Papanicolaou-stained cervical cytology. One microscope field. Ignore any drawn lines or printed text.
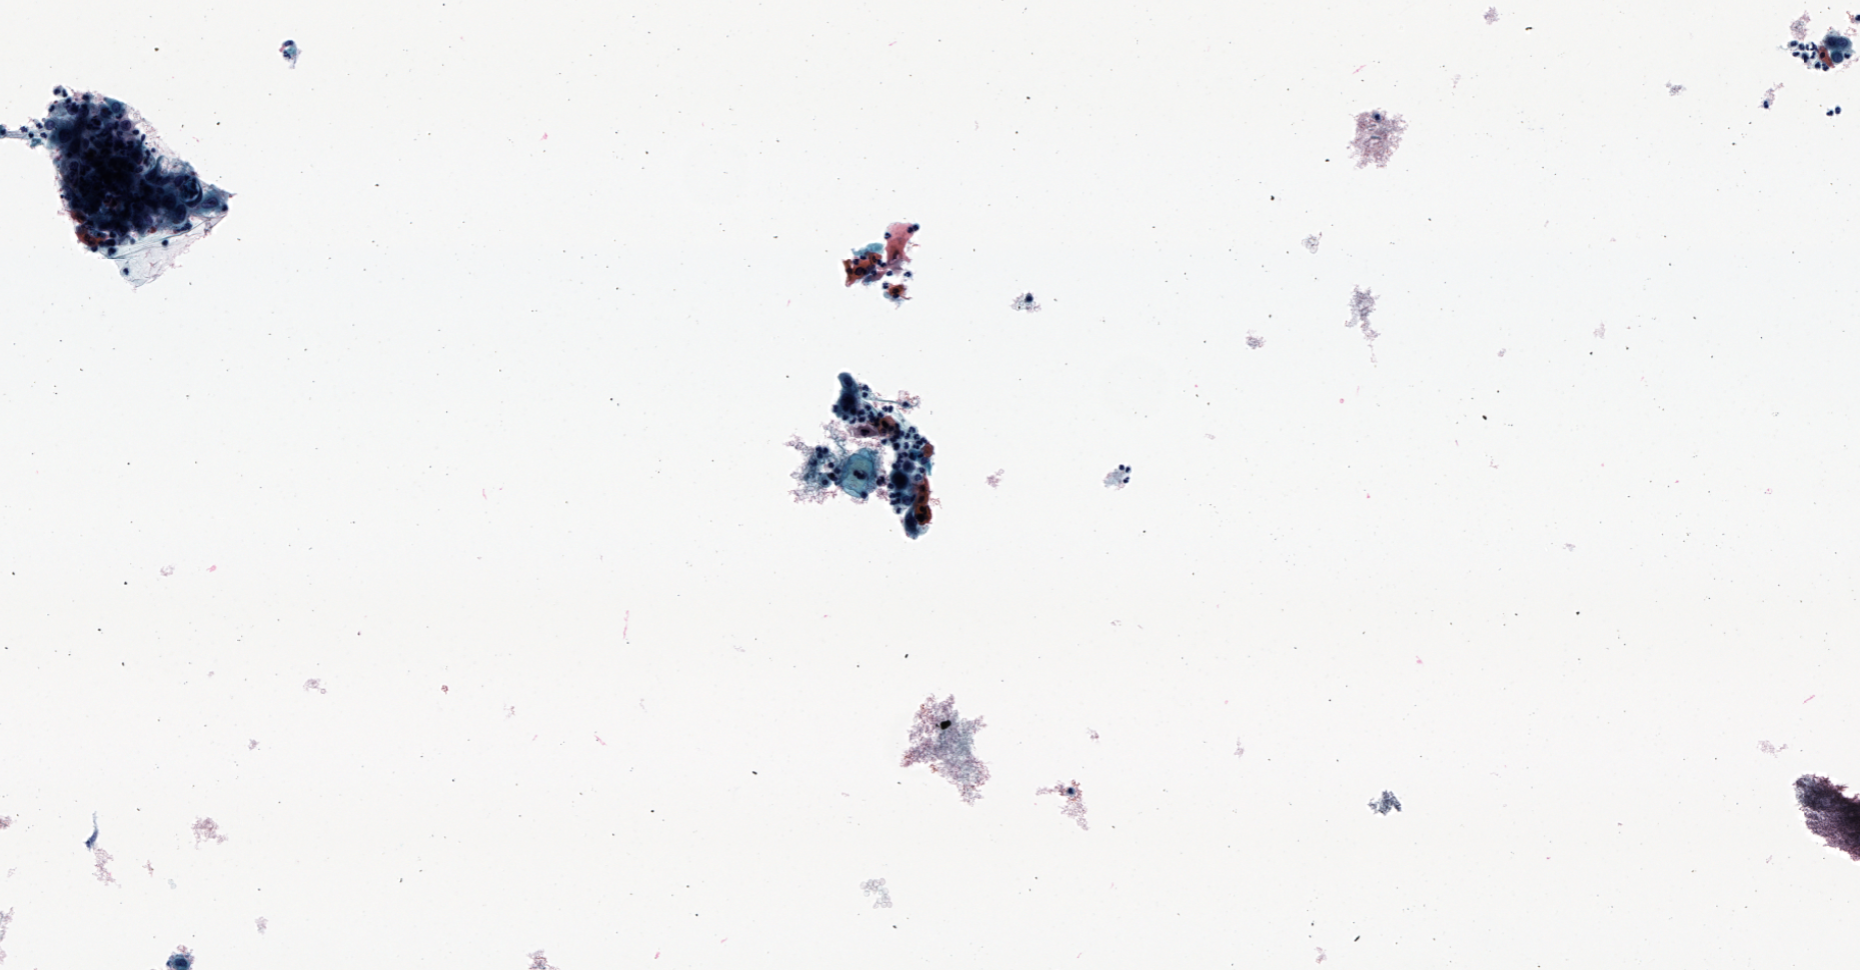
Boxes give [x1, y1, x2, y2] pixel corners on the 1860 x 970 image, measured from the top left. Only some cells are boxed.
Atypical squamous cells, cannot exclude HSIL (ASC-H) at [20, 45, 296, 280]